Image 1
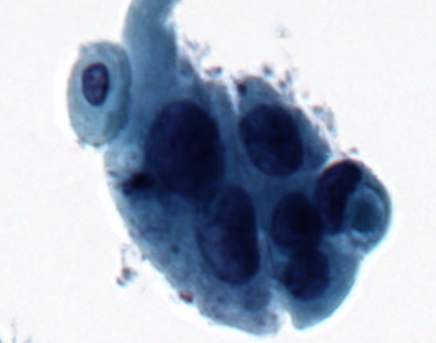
Papanicolaou-stained cervical cytology.
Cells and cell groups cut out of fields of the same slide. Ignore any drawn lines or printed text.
The finding here is HSIL.
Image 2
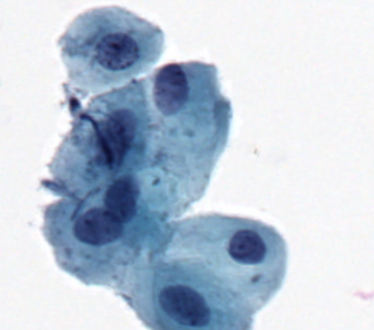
This shows squamous cell(s) with repair.
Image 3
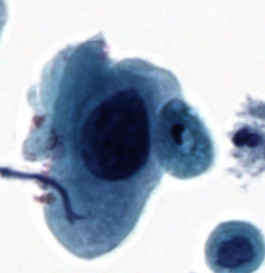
ASC-H. Category: epithelial cell abnormality, squamous.
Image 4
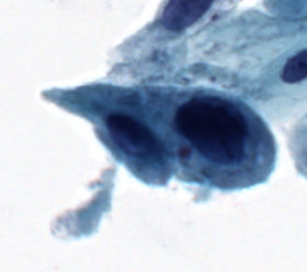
HSIL. Category: epithelial cell abnormality, squamous.
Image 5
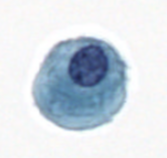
Parabasal cell(s).
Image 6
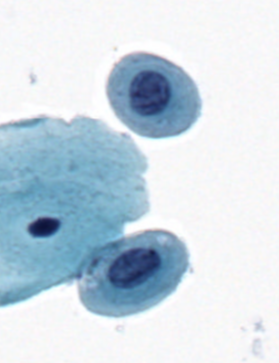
Interpretation: parabasal cell(s).